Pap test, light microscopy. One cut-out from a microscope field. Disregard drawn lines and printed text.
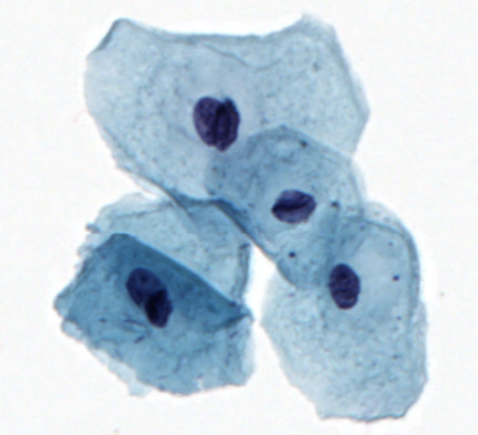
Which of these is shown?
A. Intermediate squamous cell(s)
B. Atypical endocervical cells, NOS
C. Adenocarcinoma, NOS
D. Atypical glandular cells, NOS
A. Intermediate squamous cell(s)